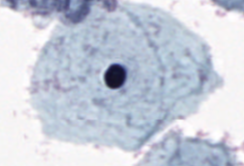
Papanicolaou-stained cervical cytology.
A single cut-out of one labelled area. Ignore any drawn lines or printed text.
This shows superficial squamous cell(s).